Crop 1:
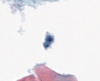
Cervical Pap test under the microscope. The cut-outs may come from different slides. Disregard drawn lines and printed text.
Interpretation: Trichomonas vaginalis.
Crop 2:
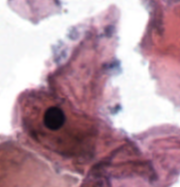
Superficial squamous cell(s).